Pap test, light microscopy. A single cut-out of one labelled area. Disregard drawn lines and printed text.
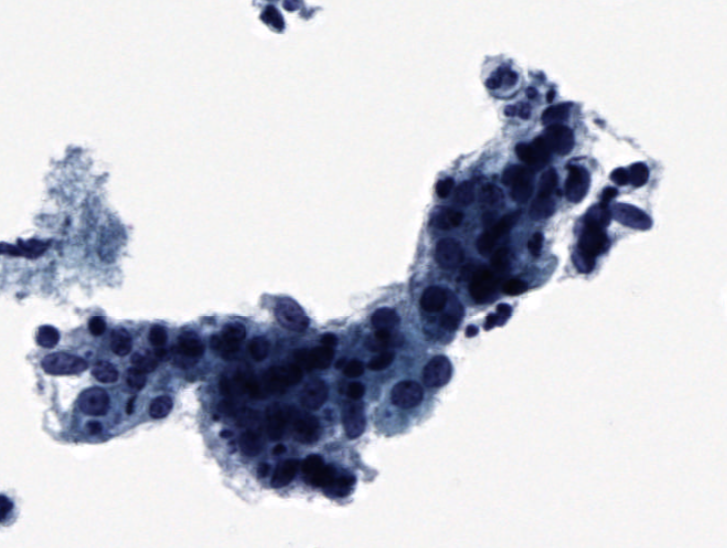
Finding: parabasal cell(s)
Category: normal cellular component